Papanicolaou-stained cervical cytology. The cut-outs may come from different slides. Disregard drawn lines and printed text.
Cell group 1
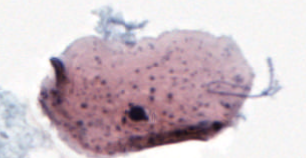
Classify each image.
Interpretation: superficial squamous cell(s).
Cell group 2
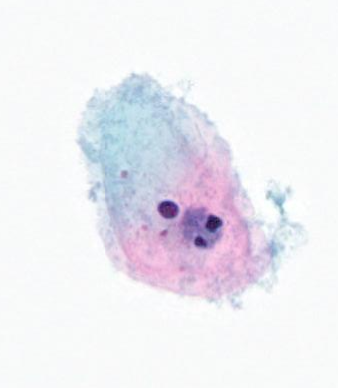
Read as superficial squamous cell(s).
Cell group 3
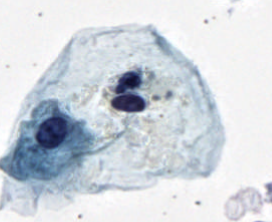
Intermediate squamous cell(s).
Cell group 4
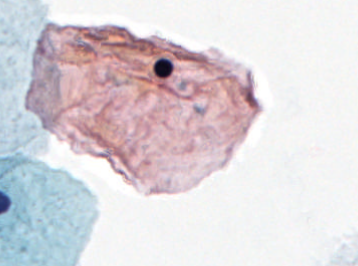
Read as superficial squamous cell(s).
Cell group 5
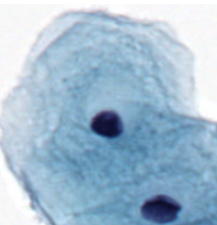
The finding here is intermediate squamous cell(s).